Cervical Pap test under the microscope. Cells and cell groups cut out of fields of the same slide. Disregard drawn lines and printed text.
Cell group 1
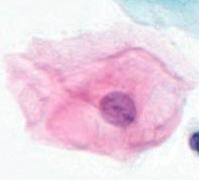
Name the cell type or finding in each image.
Read as keratotic change.
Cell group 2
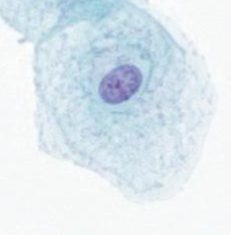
The finding here is intermediate squamous cell(s).
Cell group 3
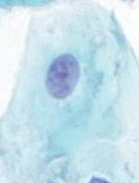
This shows intermediate squamous cell(s).
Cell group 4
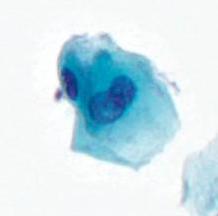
Seen here: squamous metaplasia (category: non-neoplastic finding).
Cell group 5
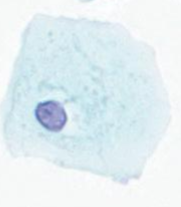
This shows intermediate squamous cell(s).
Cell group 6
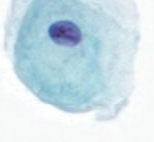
This shows intermediate squamous cell(s).
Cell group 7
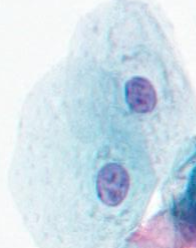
Intermediate squamous cell(s). Category: normal cellular component.
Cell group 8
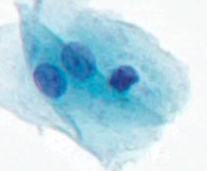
This shows intermediate squamous cell(s).